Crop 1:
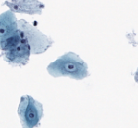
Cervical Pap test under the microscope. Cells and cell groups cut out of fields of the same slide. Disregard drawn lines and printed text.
Finding: squamous cell(s) with a perinuclear halo
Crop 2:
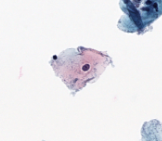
Finding: squamous cell(s) with a perinuclear halo
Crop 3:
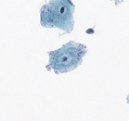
Finding: squamous cell(s) with a perinuclear halo